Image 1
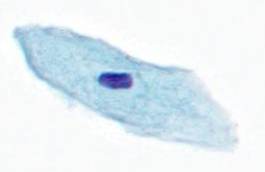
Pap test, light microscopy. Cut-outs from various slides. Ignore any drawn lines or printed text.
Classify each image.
Read as superficial squamous cell(s).
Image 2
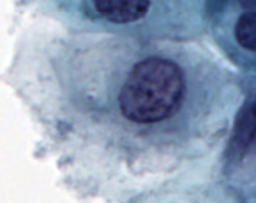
This shows ASC-US.
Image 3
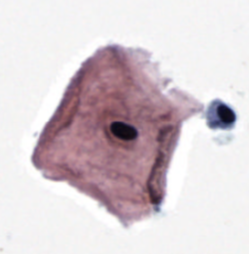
Read as superficial squamous cell(s).